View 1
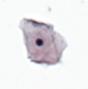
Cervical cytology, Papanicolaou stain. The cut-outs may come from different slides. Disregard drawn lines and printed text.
Superficial squamous cell(s).
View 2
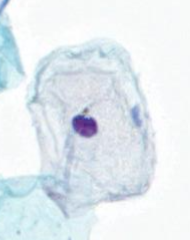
The finding here is superficial squamous cell(s).